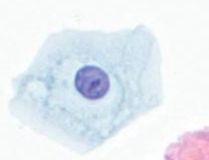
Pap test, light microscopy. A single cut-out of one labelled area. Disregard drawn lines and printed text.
{"finding": "intermediate squamous cell(s)", "category": "normal cellular component"}